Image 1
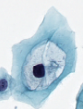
Papanicolaou-stained cervical cytology.
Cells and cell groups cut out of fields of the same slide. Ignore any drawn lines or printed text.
Interpretation: low-grade squamous intraepithelial lesion (LSIL).
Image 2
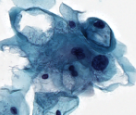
This shows low-grade squamous intraepithelial lesion (LSIL).
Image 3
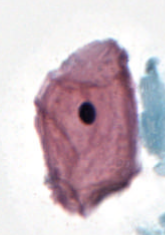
This shows superficial squamous cell(s).
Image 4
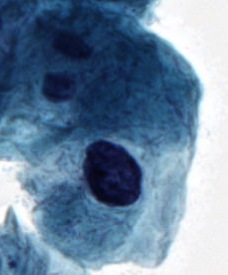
Seen here: low-grade squamous intraepithelial lesion (LSIL) (category: epithelial cell abnormality, squamous).
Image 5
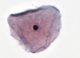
Read as superficial squamous cell(s).
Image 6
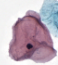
Read as superficial squamous cell(s).